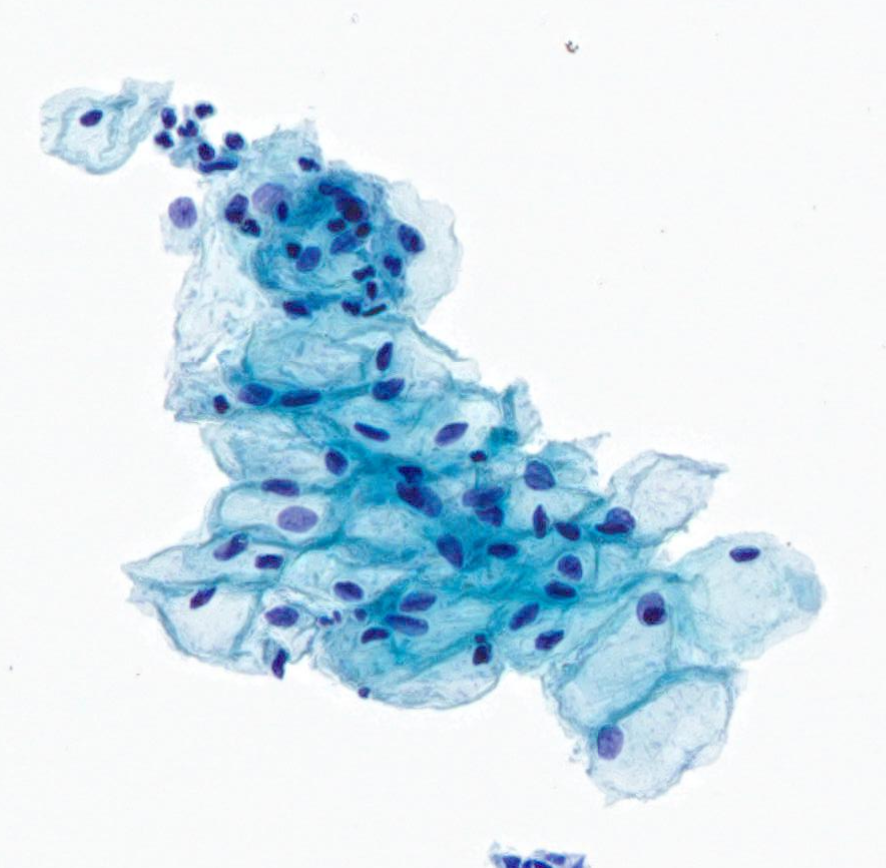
Gynecologic cytology (Pap test).
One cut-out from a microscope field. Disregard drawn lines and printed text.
{"finding": "intermediate squamous cell(s)", "category": "normal cellular component"}